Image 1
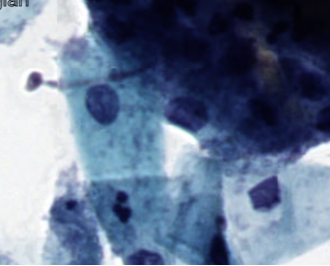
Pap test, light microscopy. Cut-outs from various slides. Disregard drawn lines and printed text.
Fungal organisms morphologically consistent with Candida spp. Category: organism.
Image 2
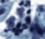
Interpretation: ASC-H.
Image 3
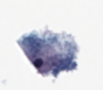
Shift in flora suggestive of bacterial vaginosis. Category: organism.
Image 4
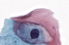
This shows LSIL.
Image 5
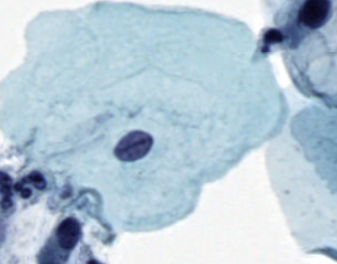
Intermediate squamous cell(s). Category: normal cellular component.